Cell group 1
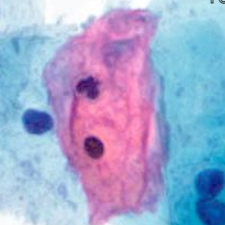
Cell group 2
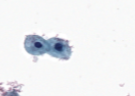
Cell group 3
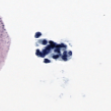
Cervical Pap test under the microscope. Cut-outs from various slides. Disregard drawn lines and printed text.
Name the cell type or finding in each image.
Cell group 1: superficial squamous cell(s)
Cell group 2: squamous metaplasia
Cell group 3: polymorphonuclear neutrophil(s)